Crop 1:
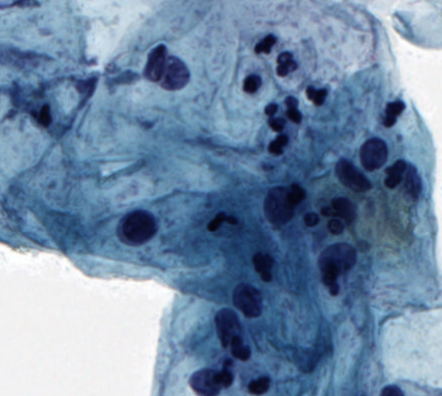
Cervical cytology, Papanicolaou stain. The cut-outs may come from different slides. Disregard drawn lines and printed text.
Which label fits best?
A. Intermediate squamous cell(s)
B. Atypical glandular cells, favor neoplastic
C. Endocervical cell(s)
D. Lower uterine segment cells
A. Intermediate squamous cell(s)
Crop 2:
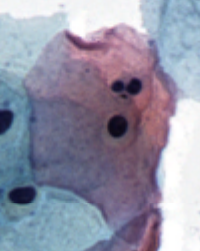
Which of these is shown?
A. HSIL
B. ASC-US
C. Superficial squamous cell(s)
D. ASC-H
C. Superficial squamous cell(s)
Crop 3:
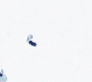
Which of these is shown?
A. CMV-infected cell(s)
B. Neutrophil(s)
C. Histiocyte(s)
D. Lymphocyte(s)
B. Neutrophil(s)